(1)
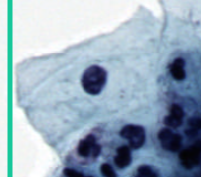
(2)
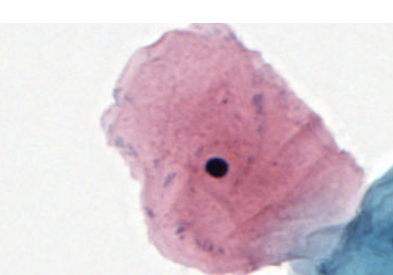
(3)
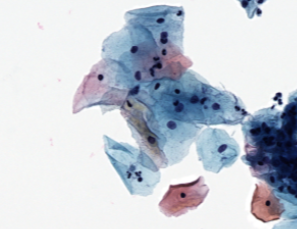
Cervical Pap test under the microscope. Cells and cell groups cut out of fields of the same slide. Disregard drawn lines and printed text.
Image 1: intermediate squamous cell(s)
Image 2: superficial squamous cell(s)
Image 3: intermediate squamous cell(s)